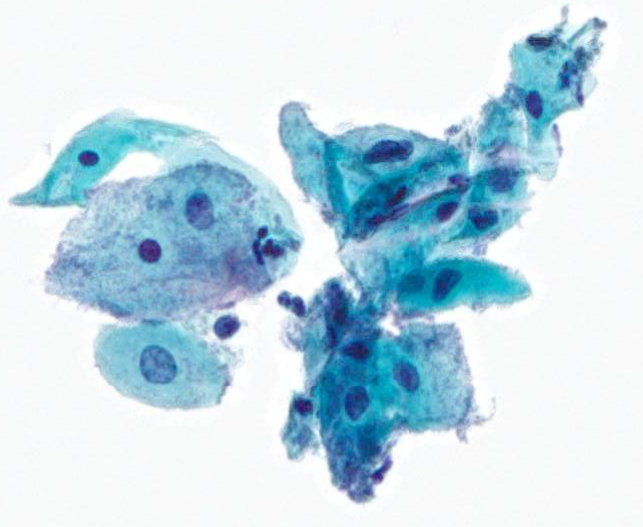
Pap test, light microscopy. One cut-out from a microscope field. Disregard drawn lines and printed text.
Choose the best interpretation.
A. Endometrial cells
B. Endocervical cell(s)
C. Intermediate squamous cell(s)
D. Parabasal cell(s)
C. Intermediate squamous cell(s)